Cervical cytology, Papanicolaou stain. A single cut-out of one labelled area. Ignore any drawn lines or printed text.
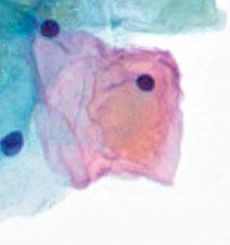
Finding: superficial squamous cell(s)
Category: normal cellular component